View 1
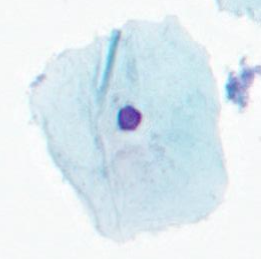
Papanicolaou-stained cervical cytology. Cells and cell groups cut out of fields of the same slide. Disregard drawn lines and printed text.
This shows intermediate squamous cell(s).
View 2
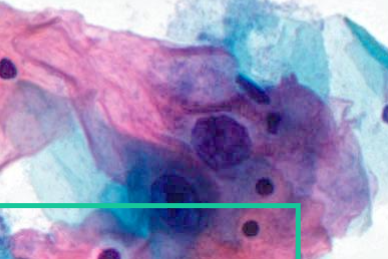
Low-grade squamous intraepithelial lesion (LSIL).
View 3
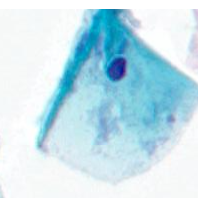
Interpretation: superficial squamous cell(s).